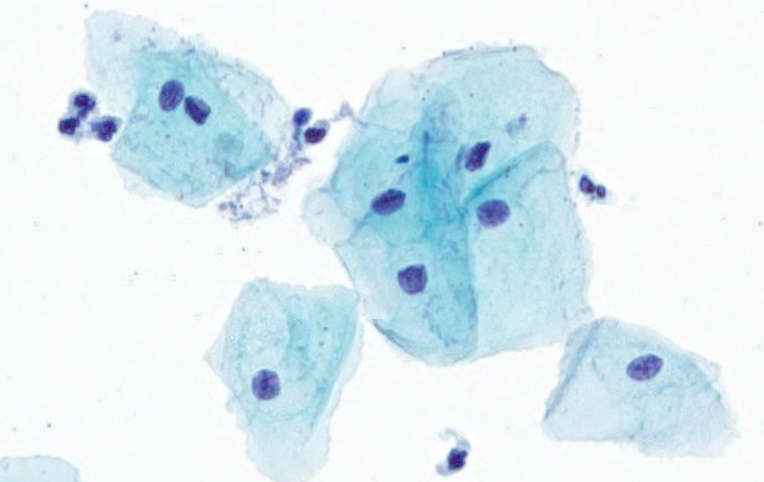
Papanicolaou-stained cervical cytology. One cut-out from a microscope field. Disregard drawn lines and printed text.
{"finding": "intermediate squamous cell(s)", "category": "normal cellular component"}